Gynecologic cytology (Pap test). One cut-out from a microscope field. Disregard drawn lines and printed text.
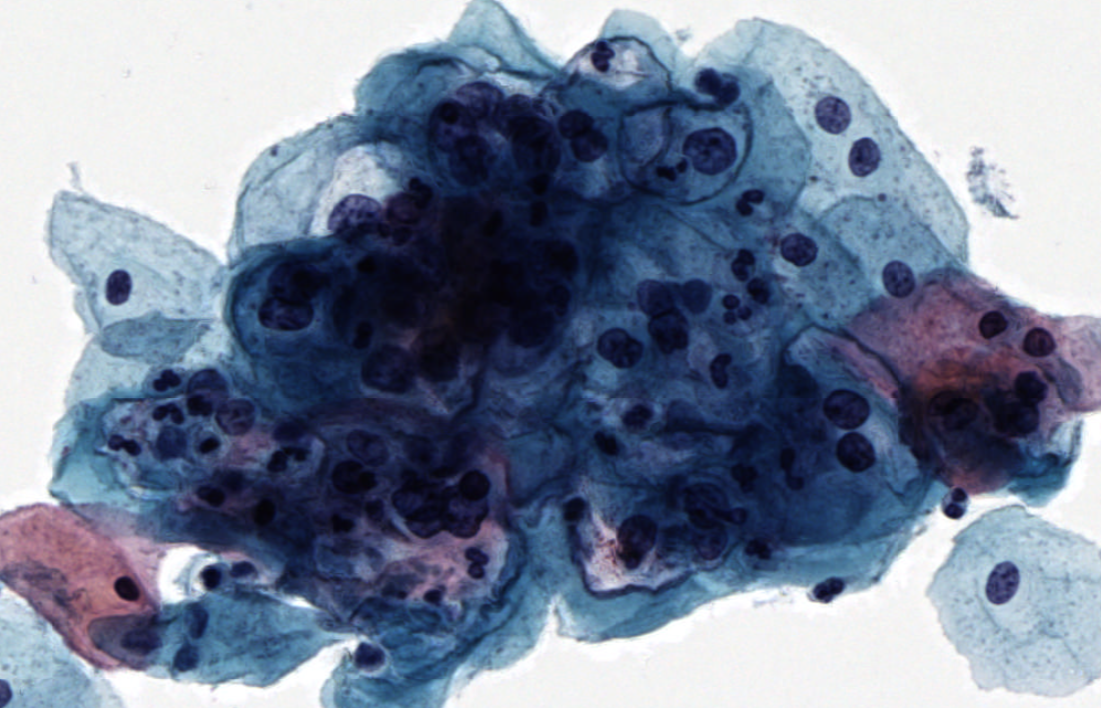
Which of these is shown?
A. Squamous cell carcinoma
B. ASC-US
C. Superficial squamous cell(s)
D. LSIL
D. LSIL